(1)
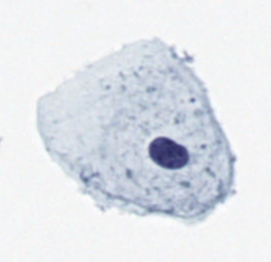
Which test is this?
Gynecologic cytology (Pap test).
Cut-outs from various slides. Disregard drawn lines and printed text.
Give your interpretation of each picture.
Superficial squamous cell(s).
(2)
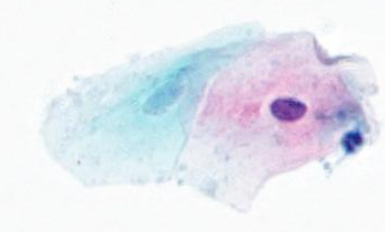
Superficial squamous cell(s).
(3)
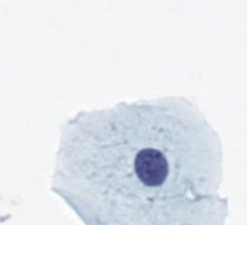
Intermediate squamous cell(s).
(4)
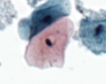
Read as superficial squamous cell(s).
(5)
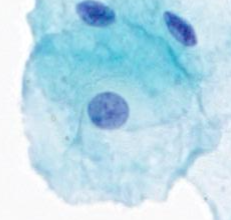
Intermediate squamous cell(s).
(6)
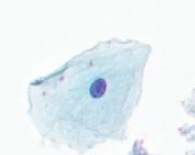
Seen here: intermediate squamous cell(s) (category: normal cellular component).
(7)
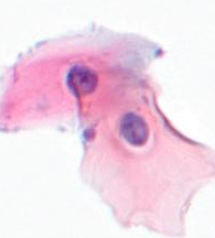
Seen here: superficial squamous cell(s) (category: normal cellular component).
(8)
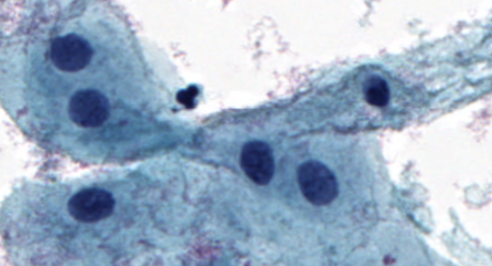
Parabasal cell(s). Category: normal cellular component.